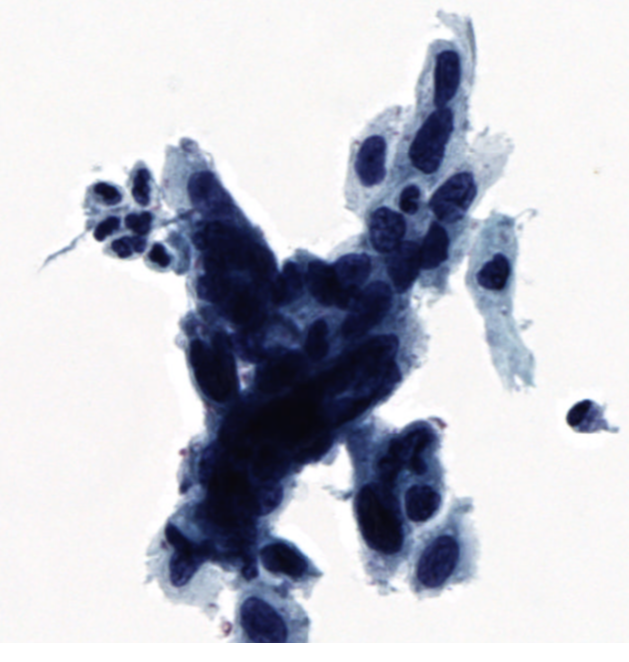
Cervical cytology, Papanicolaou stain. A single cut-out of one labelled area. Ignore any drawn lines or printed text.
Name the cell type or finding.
Interpretation: high-grade squamous intraepithelial lesion (HSIL).